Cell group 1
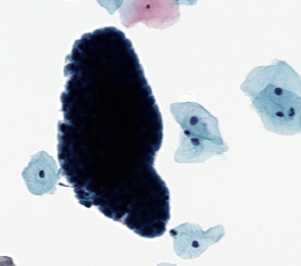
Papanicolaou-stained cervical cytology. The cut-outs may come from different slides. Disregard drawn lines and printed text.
This shows endometrial cells.
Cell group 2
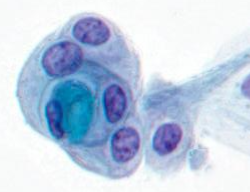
Read as ASC-H.
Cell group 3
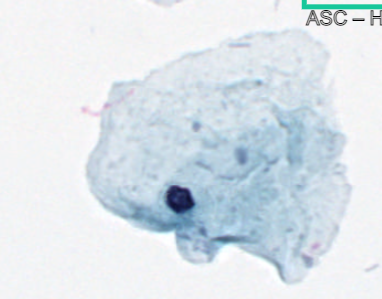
Intermediate squamous cell(s).
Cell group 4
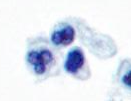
Neutrophil(s).
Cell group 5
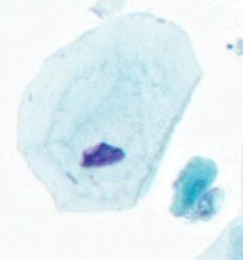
Seen here: superficial squamous cell(s) (category: normal cellular component).
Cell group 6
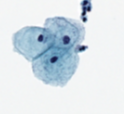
Interpretation: intermediate squamous cell(s).
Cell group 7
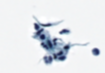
Read as endocervical glandular cell(s).
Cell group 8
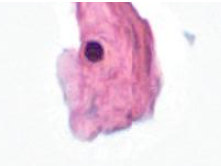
Superficial squamous cell(s). Category: normal cellular component.